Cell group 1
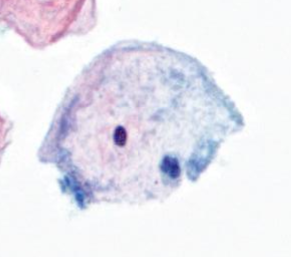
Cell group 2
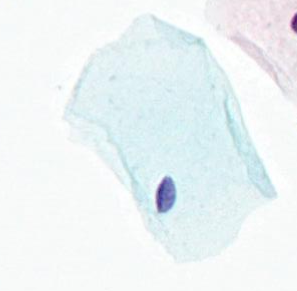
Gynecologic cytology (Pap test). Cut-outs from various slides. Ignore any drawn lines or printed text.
Cell group 1: shift in flora suggestive of bacterial vaginosis
Cell group 2: intermediate squamous cell(s)